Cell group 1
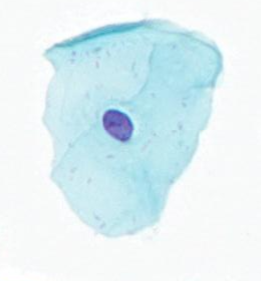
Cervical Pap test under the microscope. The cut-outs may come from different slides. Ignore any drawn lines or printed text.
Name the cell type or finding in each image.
The finding here is intermediate squamous cell(s).
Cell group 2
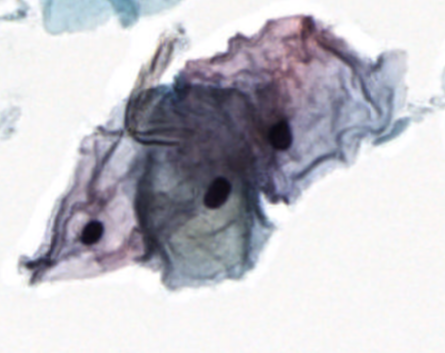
Seen here: superficial squamous cell(s) (category: normal cellular component).
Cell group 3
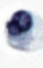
Read as neutrophil(s).
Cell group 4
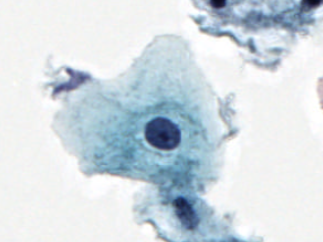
Intermediate squamous cell(s).
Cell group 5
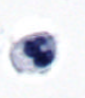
Neutrophil(s).
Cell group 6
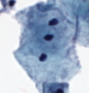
The finding here is Gardnerella vaginalis (shift in flora suggestive of bacterial vaginosis).
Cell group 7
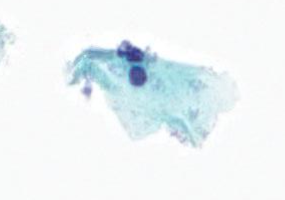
Intermediate squamous cell(s).
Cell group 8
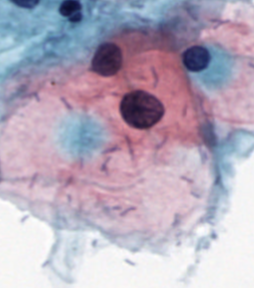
The finding here is intermediate squamous cell(s).